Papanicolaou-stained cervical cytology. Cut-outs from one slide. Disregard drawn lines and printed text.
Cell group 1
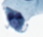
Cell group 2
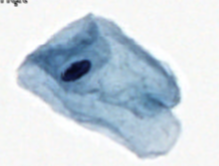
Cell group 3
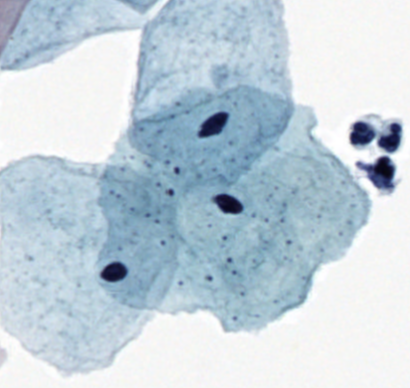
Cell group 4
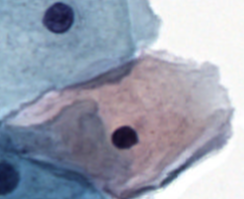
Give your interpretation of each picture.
Cell group 1: endocervical glandular cell(s)
Cell group 2: superficial squamous cell(s)
Cell group 3: superficial squamous cell(s)
Cell group 4: superficial squamous cell(s)